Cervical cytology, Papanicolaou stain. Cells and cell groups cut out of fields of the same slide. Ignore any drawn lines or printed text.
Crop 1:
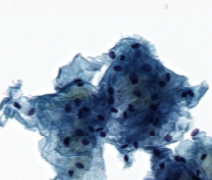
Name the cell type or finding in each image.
Intermediate squamous cell(s).
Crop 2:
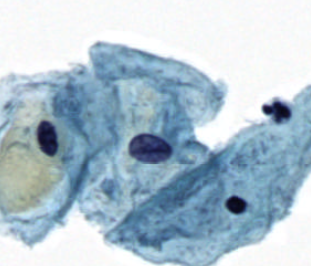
Intermediate squamous cell(s).
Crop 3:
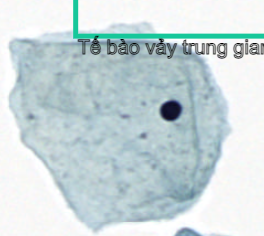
Superficial squamous cell(s).
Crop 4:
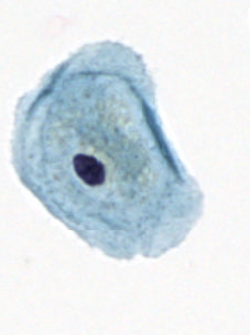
The finding here is intermediate squamous cell(s).
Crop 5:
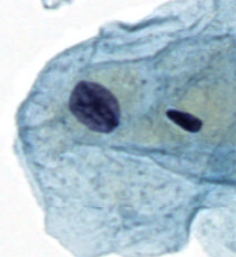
The finding here is intermediate squamous cell(s).
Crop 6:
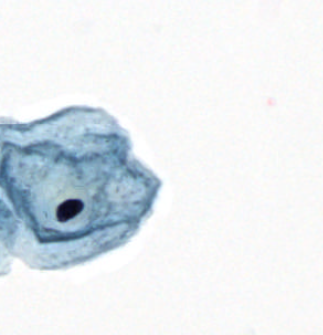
Superficial squamous cell(s).
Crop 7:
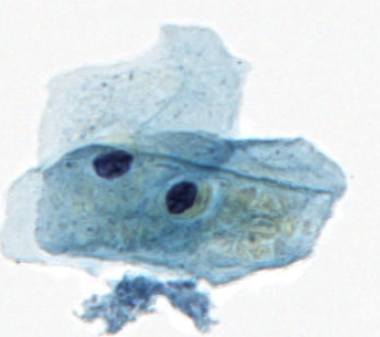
Interpretation: intermediate squamous cell(s).
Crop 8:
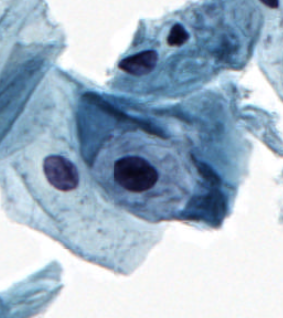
ASC-US. Category: epithelial cell abnormality, squamous.